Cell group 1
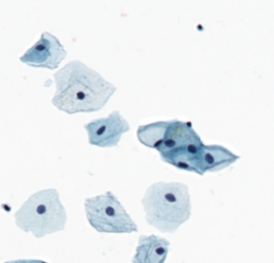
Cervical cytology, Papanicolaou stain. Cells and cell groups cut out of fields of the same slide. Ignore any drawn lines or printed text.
Finding: intermediate squamous cell(s)
Category: normal cellular component
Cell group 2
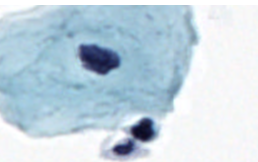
Finding: intermediate squamous cell(s)
Category: normal cellular component
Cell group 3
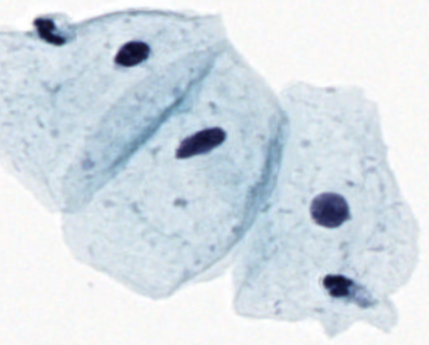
Finding: intermediate squamous cell(s)
Category: normal cellular component
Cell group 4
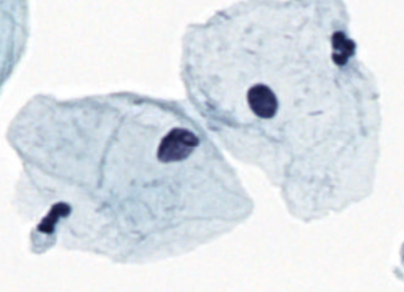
Finding: intermediate squamous cell(s)
Category: normal cellular component
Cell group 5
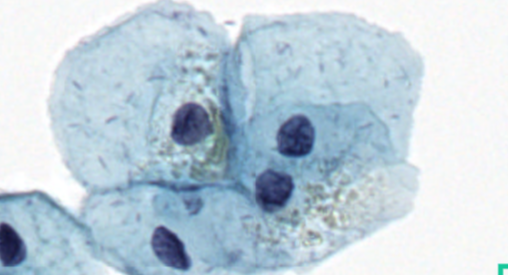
Finding: intermediate squamous cell(s)
Category: normal cellular component